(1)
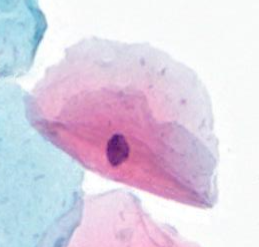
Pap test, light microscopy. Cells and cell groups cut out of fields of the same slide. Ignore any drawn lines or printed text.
{"finding": "superficial squamous cell(s)", "category": "normal cellular component"}
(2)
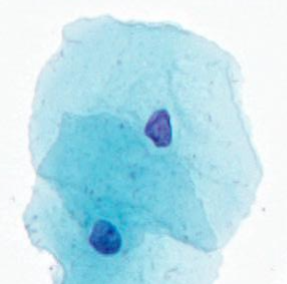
{"finding": "intermediate squamous cell(s)", "category": "normal cellular component"}
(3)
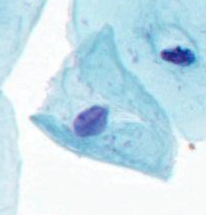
{"finding": "intermediate squamous cell(s)", "category": "normal cellular component"}
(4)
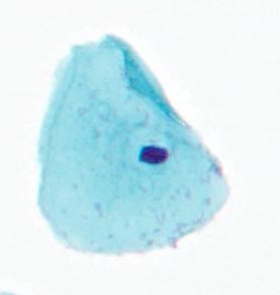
{"finding": "superficial squamous cell(s)", "category": "normal cellular component"}